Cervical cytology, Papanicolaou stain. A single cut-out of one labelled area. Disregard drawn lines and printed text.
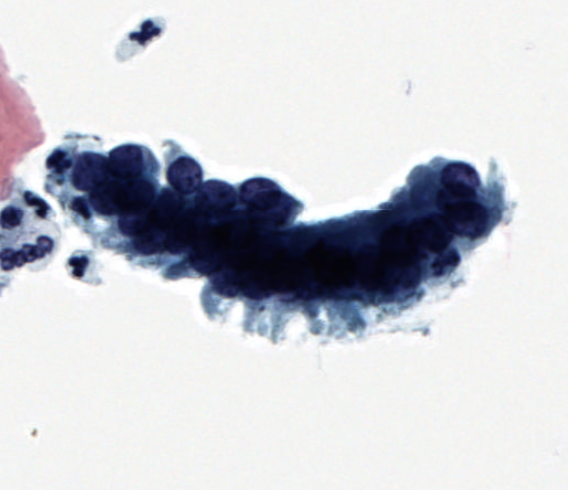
This shows endocervical glandular cell(s).